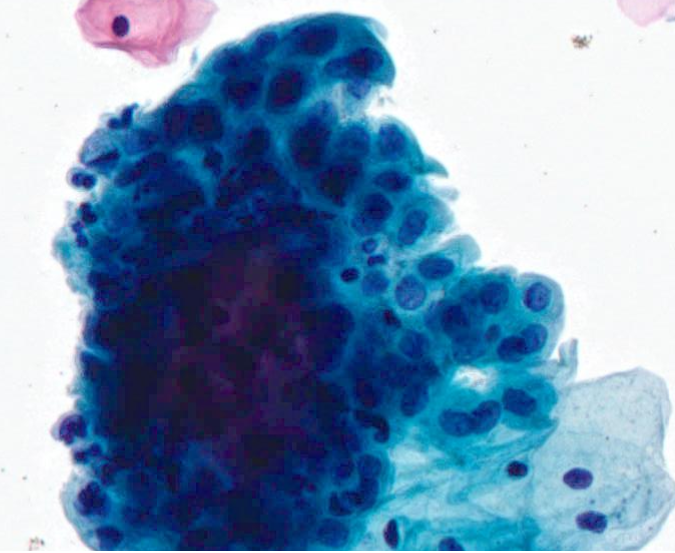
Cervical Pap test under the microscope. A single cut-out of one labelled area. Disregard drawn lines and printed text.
{"finding": "ASC-H", "category": "epithelial cell abnormality, squamous"}